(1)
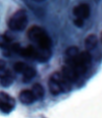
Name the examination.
Gynecologic cytology (Pap test).
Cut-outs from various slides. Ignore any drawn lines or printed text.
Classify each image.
Interpretation: neutrophil(s).
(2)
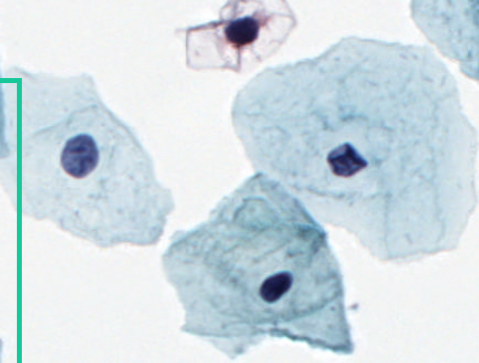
The finding here is intermediate squamous cell(s).
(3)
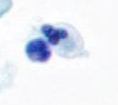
Interpretation: neutrophil(s).
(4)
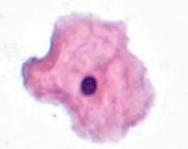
This shows superficial squamous cell(s).
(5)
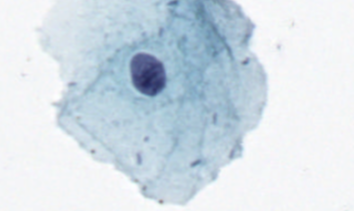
Read as intermediate squamous cell(s).
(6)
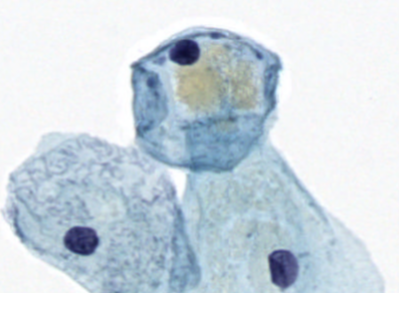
Interpretation: intermediate squamous cell(s).
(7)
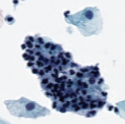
Interpretation: neutrophil(s).
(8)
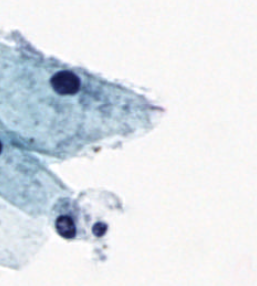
Read as intermediate squamous cell(s).